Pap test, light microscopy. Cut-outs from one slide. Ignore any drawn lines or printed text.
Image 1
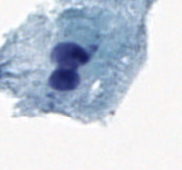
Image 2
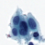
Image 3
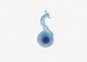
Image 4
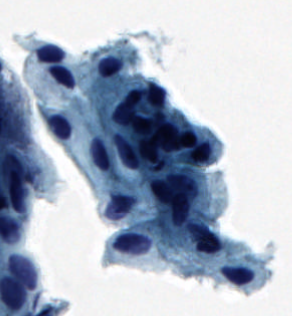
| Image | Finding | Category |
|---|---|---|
| 1 | intermediate squamous cell(s) | normal cellular component |
| 2 | parabasal cell(s) | normal cellular component |
| 3 | parabasal cell(s) | normal cellular component |
| 4 | parabasal cell(s) | normal cellular component |